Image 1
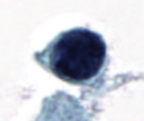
Pap test, light microscopy.
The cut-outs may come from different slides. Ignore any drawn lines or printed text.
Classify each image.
Read as adenocarcinoma, NOS.
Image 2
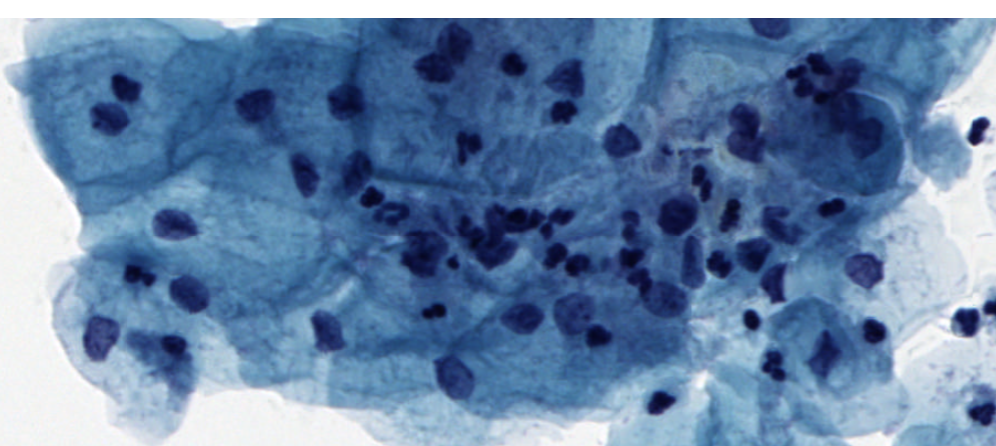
This shows intermediate squamous cell(s).
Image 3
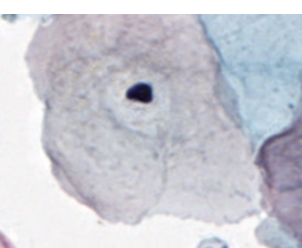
Interpretation: superficial squamous cell(s).
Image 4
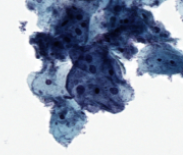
Interpretation: shift in flora suggestive of bacterial vaginosis.
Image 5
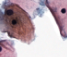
Interpretation: keratotic change.